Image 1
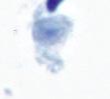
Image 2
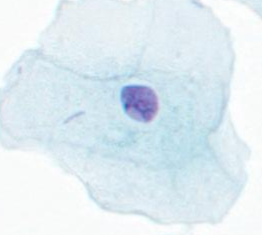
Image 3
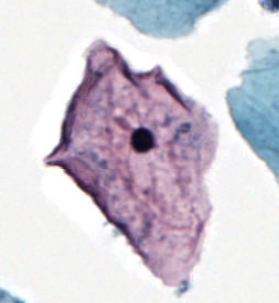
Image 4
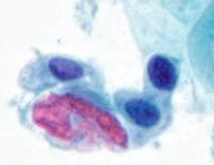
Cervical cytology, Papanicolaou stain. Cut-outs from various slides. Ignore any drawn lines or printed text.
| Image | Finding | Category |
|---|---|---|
| 1 | Trichomonas vaginalis | organism |
| 2 | intermediate squamous cell(s) | normal cellular component |
| 3 | superficial squamous cell(s) | normal cellular component |
| 4 | squamous metaplasia | non-neoplastic finding |